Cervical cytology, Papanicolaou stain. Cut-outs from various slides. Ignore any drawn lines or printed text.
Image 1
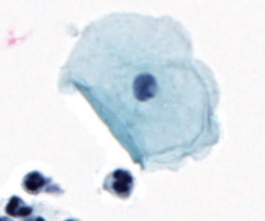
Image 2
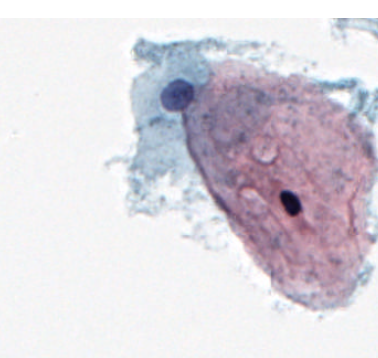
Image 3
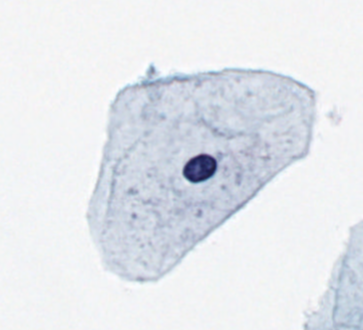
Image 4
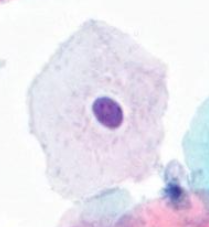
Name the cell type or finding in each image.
Image 1: intermediate squamous cell(s)
Image 2: Gardnerella vaginalis
Image 3: superficial squamous cell(s)
Image 4: intermediate squamous cell(s)